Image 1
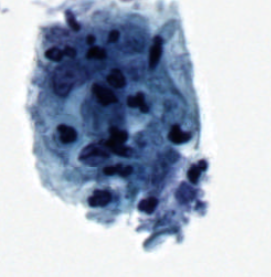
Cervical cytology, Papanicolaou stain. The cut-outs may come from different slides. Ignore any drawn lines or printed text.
{"finding": "neutrophil(s)"}
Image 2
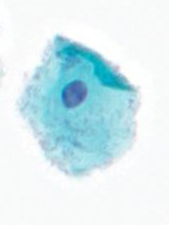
{"finding": "intermediate squamous cell(s)", "category": "normal cellular component"}
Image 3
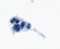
{"finding": "neutrophil(s)"}
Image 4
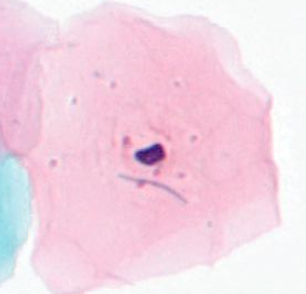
{"finding": "superficial squamous cell(s)", "category": "normal cellular component"}